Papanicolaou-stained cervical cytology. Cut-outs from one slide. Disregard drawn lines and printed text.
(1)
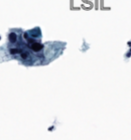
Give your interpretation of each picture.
This shows low-grade squamous intraepithelial lesion (LSIL).
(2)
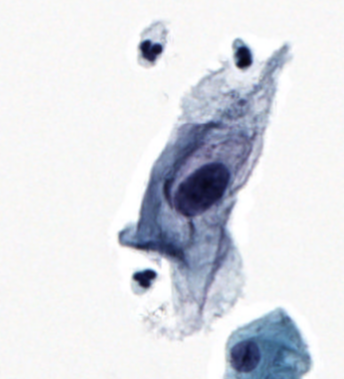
Low-grade squamous intraepithelial lesion (LSIL).
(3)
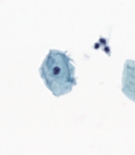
Read as intermediate squamous cell(s).
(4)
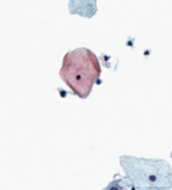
Read as superficial squamous cell(s).
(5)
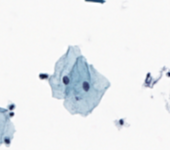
Intermediate squamous cell(s). Category: normal cellular component.
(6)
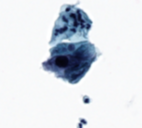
Read as low-grade squamous intraepithelial lesion (LSIL).